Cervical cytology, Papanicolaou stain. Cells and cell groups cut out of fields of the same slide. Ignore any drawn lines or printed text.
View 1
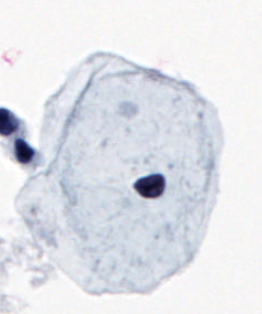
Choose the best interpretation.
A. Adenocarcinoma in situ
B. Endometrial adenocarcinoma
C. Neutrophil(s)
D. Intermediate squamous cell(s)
D. Intermediate squamous cell(s)
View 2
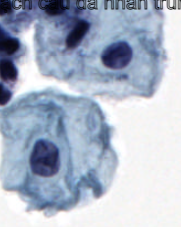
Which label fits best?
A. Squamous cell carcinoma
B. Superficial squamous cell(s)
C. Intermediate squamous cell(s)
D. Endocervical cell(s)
C. Intermediate squamous cell(s)